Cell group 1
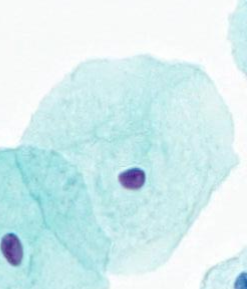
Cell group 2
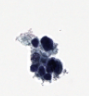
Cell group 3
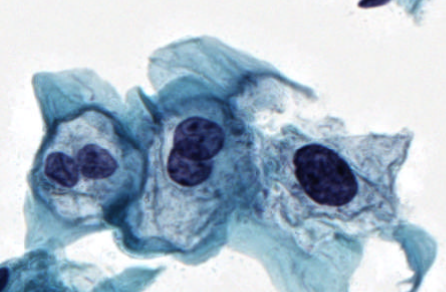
Papanicolaou-stained cervical cytology.
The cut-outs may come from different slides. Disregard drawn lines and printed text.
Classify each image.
Cell group 1: superficial squamous cell(s)
Cell group 2: high-grade squamous intraepithelial lesion (HSIL)
Cell group 3: low-grade squamous intraepithelial lesion (LSIL)